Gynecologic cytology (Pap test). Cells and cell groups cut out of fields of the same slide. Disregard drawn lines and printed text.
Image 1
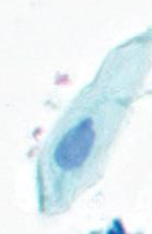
Squamous metaplasia. Category: non-neoplastic finding.
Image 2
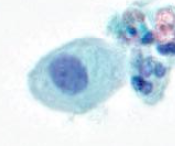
This shows squamous metaplasia.